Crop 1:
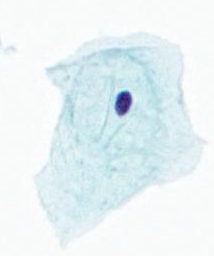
Cervical cytology, Papanicolaou stain.
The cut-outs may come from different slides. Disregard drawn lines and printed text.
The finding here is superficial squamous cell(s).
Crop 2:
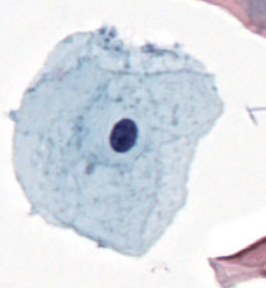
Seen here: intermediate squamous cell(s) (category: normal cellular component).
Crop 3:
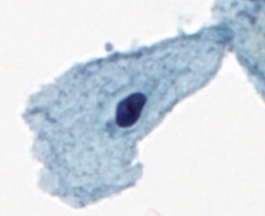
Seen here: intermediate squamous cell(s) (category: normal cellular component).
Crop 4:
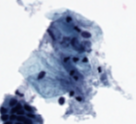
Read as Gardnerella vaginalis.
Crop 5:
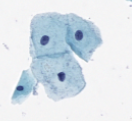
This shows intermediate squamous cell(s).